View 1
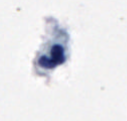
Cervical Pap test under the microscope.
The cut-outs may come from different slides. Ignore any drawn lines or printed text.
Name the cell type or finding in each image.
Neutrophil(s).
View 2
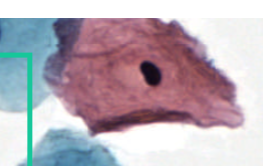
Interpretation: superficial squamous cell(s).
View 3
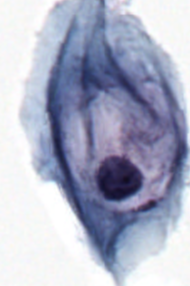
This shows low-grade squamous intraepithelial lesion (LSIL).
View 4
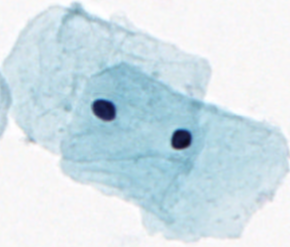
This shows intermediate squamous cell(s).
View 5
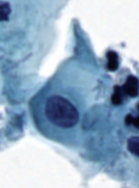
Read as squamous metaplasia.